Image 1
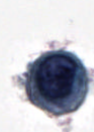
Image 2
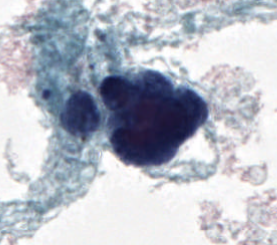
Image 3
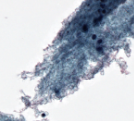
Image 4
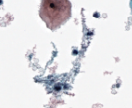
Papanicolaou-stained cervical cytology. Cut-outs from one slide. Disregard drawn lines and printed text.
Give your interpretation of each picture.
Image 1: atypical glandular cells, not otherwise specified (AGC-NOS)
Image 2: atypical glandular cells, not otherwise specified (AGC-NOS)
Image 3: fungal organisms morphologically consistent with Candida spp.
Image 4: fungal organisms morphologically consistent with Candida spp.